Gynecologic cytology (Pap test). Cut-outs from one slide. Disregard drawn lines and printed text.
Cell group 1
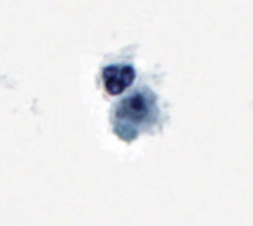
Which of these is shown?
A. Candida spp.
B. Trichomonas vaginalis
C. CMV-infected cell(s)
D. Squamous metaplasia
B. Trichomonas vaginalis
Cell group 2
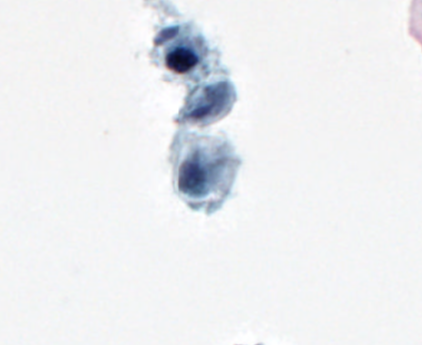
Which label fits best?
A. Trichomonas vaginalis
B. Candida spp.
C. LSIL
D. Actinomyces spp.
A. Trichomonas vaginalis
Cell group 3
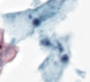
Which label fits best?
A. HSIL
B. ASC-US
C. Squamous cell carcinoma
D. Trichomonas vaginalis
D. Trichomonas vaginalis